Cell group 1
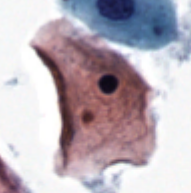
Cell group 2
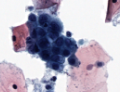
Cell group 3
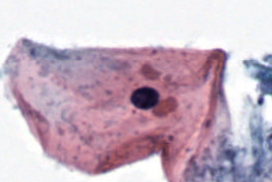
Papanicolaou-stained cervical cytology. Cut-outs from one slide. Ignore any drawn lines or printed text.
Cell group 1: superficial squamous cell(s)
Cell group 2: endocervical cell(s)
Cell group 3: superficial squamous cell(s)